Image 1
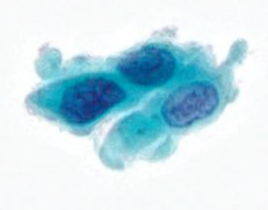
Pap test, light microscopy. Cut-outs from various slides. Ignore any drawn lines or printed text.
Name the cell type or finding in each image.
High-grade squamous intraepithelial lesion (HSIL).
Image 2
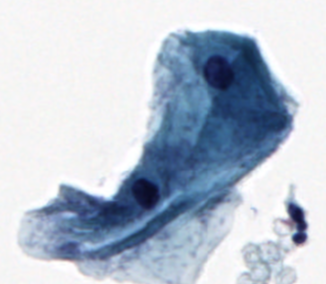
Intermediate squamous cell(s).